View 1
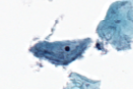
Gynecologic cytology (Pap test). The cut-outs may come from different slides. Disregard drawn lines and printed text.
Finding: shift in flora suggestive of bacterial vaginosis
Category: organism
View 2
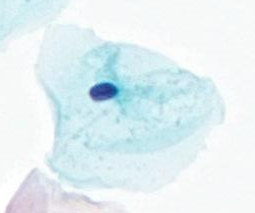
Finding: intermediate squamous cell(s)
Category: normal cellular component
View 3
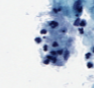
Finding: neutrophil(s)
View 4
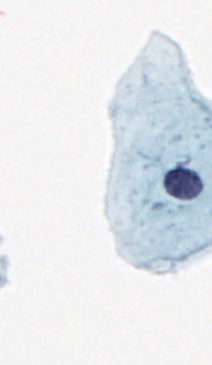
Finding: intermediate squamous cell(s)
Category: normal cellular component
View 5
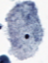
Finding: shift in flora suggestive of bacterial vaginosis
Category: organism